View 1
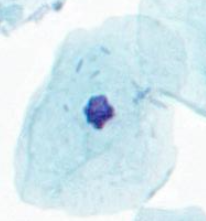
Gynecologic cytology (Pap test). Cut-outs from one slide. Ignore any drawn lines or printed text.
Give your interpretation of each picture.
Superficial squamous cell(s). Category: normal cellular component.
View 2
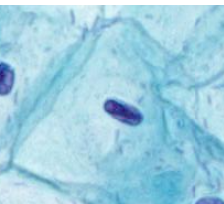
This shows superficial squamous cell(s).